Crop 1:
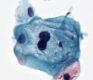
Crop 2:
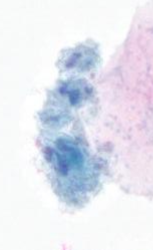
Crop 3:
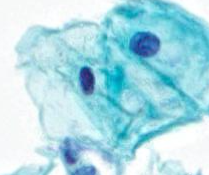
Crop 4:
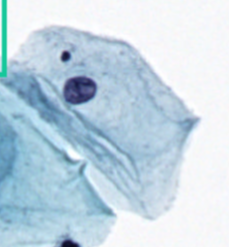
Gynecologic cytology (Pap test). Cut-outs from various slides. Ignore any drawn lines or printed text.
Crop 1: LSIL
Crop 2: Trichomonas vaginalis
Crop 3: LSIL
Crop 4: intermediate squamous cell(s)